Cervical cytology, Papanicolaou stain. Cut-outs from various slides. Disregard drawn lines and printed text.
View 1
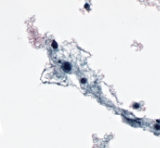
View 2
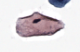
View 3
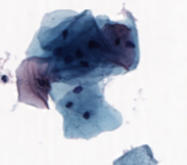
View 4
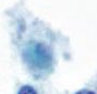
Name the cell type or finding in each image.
View 1: Candida spp.
View 2: superficial squamous cell(s)
View 3: intermediate squamous cell(s)
View 4: Trichomonas vaginalis